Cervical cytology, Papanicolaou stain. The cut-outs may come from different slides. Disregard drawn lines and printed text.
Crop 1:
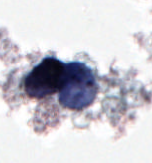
High-grade squamous intraepithelial lesion (HSIL).
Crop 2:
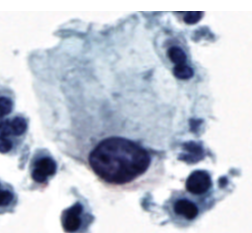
Read as low-grade squamous intraepithelial lesion (LSIL).
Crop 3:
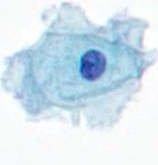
Seen here: intermediate squamous cell(s) (category: normal cellular component).